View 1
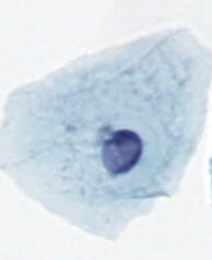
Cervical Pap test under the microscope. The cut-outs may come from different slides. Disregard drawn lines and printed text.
Intermediate squamous cell(s). Category: normal cellular component.
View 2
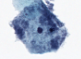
Gardnerella vaginalis. Category: organism.
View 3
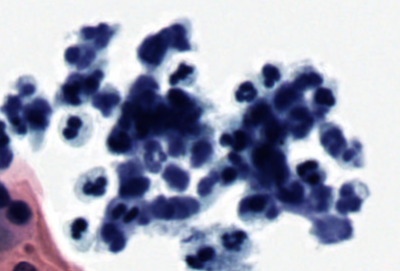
Interpretation: polymorphonuclear neutrophil(s).
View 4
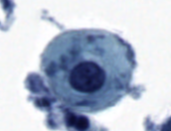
Interpretation: parabasal cell(s).
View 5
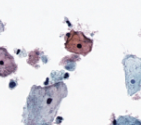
Seen here: Trichomonas vaginalis (category: organism).
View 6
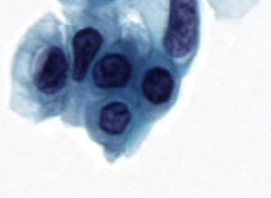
This shows low-grade squamous intraepithelial lesion (LSIL).
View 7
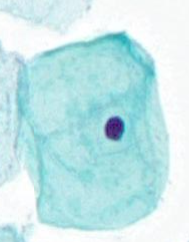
Seen here: superficial squamous cell(s) (category: normal cellular component).
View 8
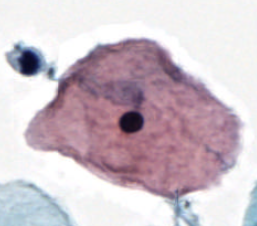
Superficial squamous cell(s).